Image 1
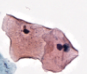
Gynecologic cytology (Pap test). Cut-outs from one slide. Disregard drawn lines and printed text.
{"finding": "superficial squamous cell(s)", "category": "normal cellular component"}
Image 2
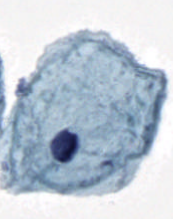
{"finding": "intermediate squamous cell(s)", "category": "normal cellular component"}
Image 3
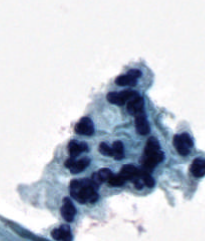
{"finding": "neutrophil(s)"}
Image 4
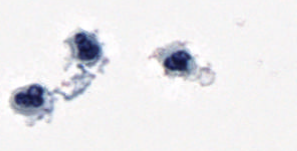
{"finding": "neutrophil(s)"}
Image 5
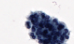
{"finding": "neutrophil(s)"}
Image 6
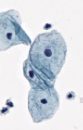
{"finding": "intermediate squamous cell(s)", "category": "normal cellular component"}